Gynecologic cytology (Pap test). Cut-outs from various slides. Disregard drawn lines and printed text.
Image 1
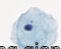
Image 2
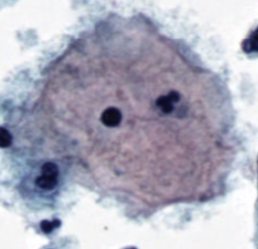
Image 1: intermediate squamous cell(s)
Image 2: superficial squamous cell(s)